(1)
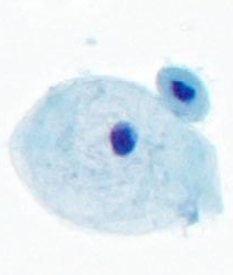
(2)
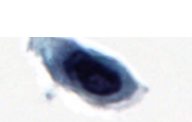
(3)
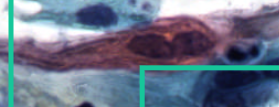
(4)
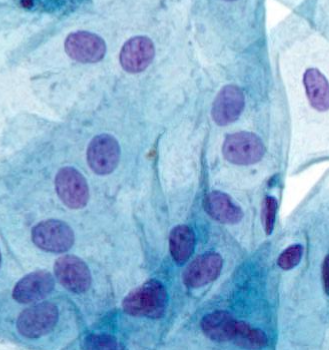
Papanicolaou-stained cervical cytology.
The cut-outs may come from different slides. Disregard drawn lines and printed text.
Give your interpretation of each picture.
Image 1: intermediate squamous cell(s)
Image 2: ASC-H
Image 3: high-grade squamous intraepithelial lesion (HSIL)
Image 4: intermediate squamous cell(s)